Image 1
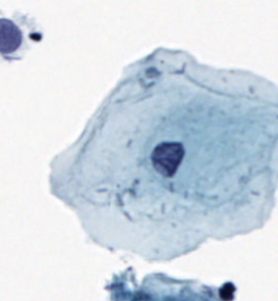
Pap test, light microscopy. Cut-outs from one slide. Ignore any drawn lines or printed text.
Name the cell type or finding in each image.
The finding here is intermediate squamous cell(s).
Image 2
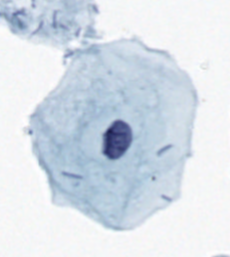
Read as intermediate squamous cell(s).
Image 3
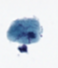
Squamous metaplasia. Category: non-neoplastic finding.
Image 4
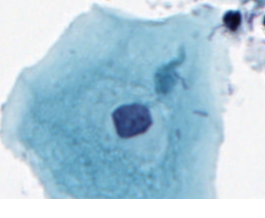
This shows intermediate squamous cell(s).
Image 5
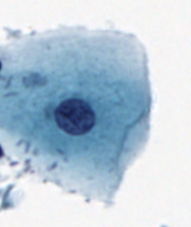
The finding here is intermediate squamous cell(s).